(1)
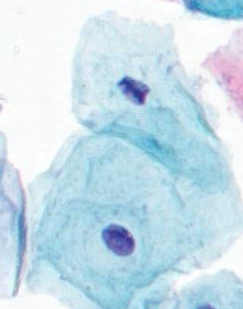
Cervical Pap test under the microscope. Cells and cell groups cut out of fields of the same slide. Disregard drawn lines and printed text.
{"finding": "intermediate squamous cell(s)", "category": "normal cellular component"}
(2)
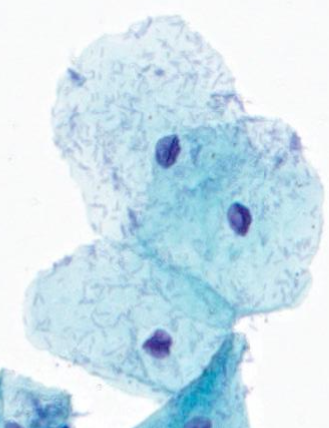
{"finding": "intermediate squamous cell(s)", "category": "normal cellular component"}
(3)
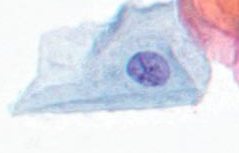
{"finding": "intermediate squamous cell(s)", "category": "normal cellular component"}
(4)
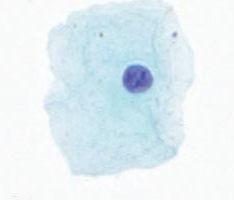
{"finding": "intermediate squamous cell(s)", "category": "normal cellular component"}
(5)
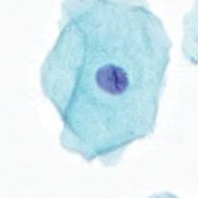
{"finding": "intermediate squamous cell(s)", "category": "normal cellular component"}
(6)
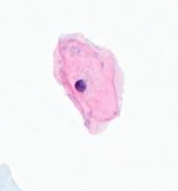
{"finding": "superficial squamous cell(s)", "category": "normal cellular component"}
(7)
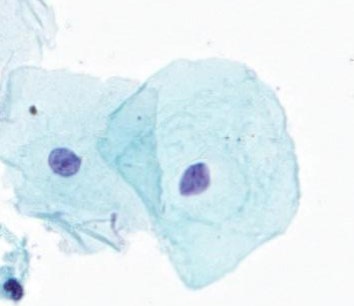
{"finding": "intermediate squamous cell(s)", "category": "normal cellular component"}
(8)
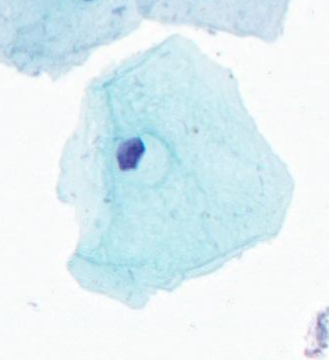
{"finding": "intermediate squamous cell(s)", "category": "normal cellular component"}